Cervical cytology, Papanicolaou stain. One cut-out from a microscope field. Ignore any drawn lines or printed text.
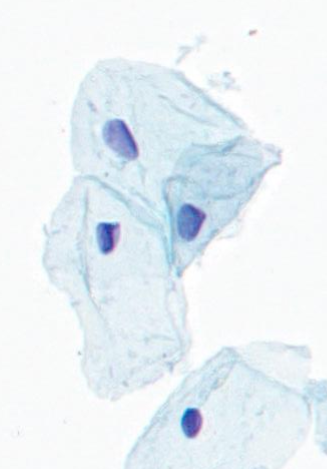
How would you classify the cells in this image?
Intermediate squamous cell(s).